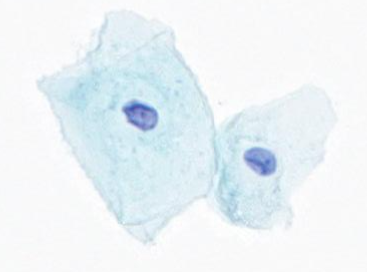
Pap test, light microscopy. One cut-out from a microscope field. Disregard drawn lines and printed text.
{"finding": "intermediate squamous cell(s)", "category": "normal cellular component"}